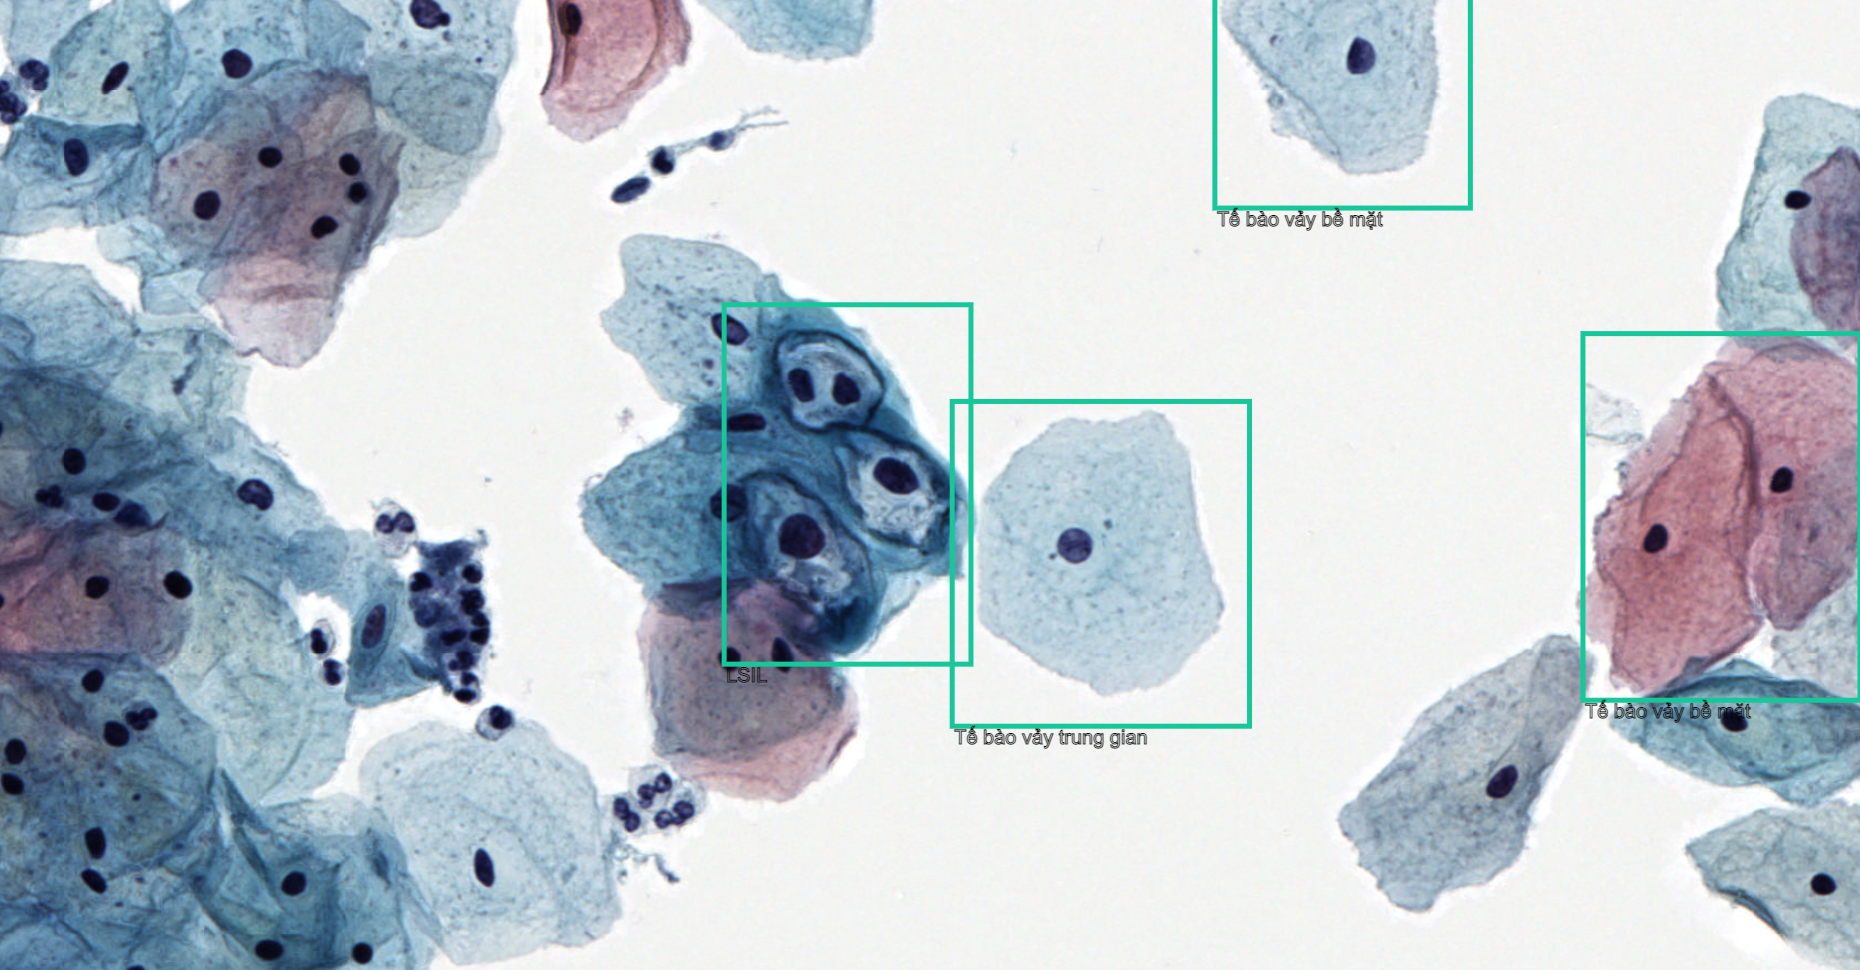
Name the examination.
Papanicolaou-stained cervical cytology.
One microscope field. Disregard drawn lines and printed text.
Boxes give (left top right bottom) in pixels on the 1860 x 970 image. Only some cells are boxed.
1. Intermediate squamous cell(s): (303 694 672 947)
2. LSIL: (724 305 971 664)
3. Intermediate squamous cell(s): (1215 0 1470 208)
4. Superficial squamous cell(s): (1583 334 1860 700)